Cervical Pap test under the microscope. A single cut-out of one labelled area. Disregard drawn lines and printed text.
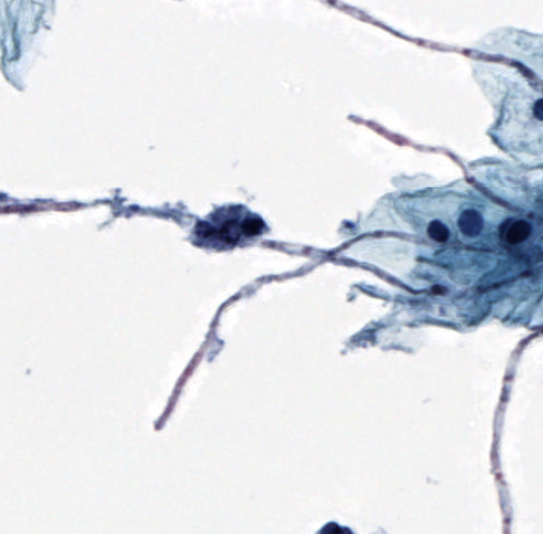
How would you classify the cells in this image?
Read as fungal organisms morphologically consistent with Candida spp.